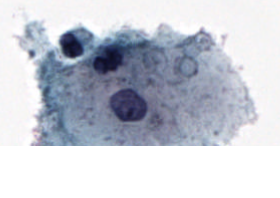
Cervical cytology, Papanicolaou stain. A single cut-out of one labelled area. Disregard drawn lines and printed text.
Intermediate squamous cell(s). Category: normal cellular component.